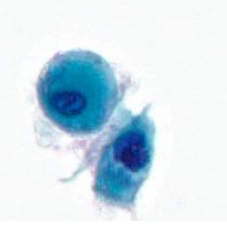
Cervical Pap test under the microscope.
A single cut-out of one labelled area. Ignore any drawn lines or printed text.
Finding: squamous metaplasia
Category: non-neoplastic finding